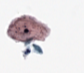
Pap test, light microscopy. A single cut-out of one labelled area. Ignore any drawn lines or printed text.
Seen here: superficial squamous cell(s) (category: normal cellular component).